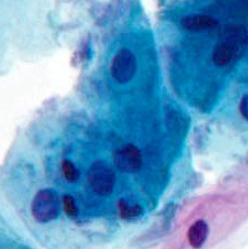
Cervical cytology, Papanicolaou stain.
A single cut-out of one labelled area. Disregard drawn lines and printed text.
Finding: intermediate squamous cell(s)
Category: normal cellular component